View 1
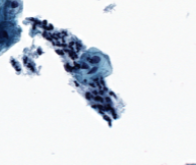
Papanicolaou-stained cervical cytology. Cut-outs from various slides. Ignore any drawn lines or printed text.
Finding: polymorphonuclear neutrophil(s)
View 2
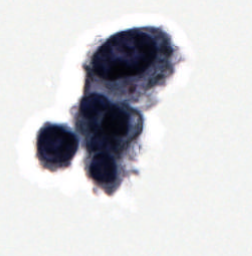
Finding: HSIL
Category: epithelial cell abnormality, squamous
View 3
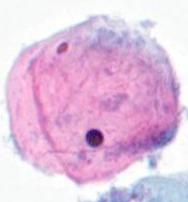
Finding: Gardnerella vaginalis (shift in flora suggestive of bacterial vaginosis)
Category: organism
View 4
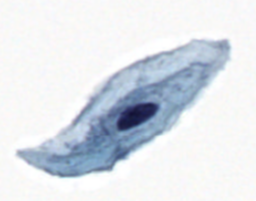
Finding: intermediate squamous cell(s)
Category: normal cellular component
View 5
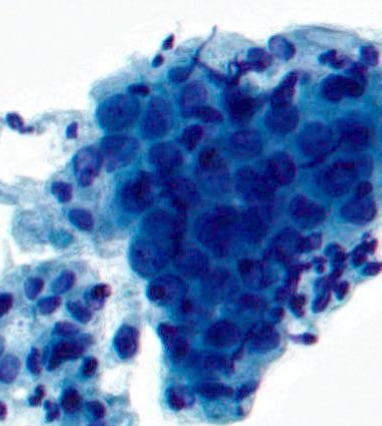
Finding: atypical endocervical cells, favor neoplastic
Category: epithelial cell abnormality, glandular